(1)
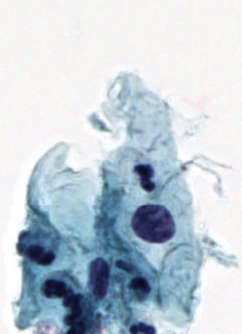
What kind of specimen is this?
Gynecologic cytology (Pap test).
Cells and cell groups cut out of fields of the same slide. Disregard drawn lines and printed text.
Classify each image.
Intermediate squamous cell(s). Category: normal cellular component.
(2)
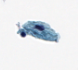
Read as intermediate squamous cell(s).
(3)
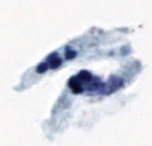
Polymorphonuclear neutrophil(s).
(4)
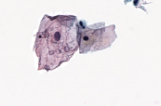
Interpretation: keratotic change.